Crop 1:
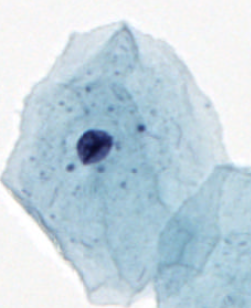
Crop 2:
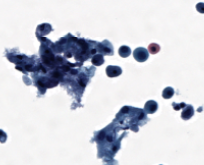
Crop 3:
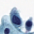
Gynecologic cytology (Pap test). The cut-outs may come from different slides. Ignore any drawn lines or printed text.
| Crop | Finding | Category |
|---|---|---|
| 1 | intermediate squamous cell(s) | normal cellular component |
| 2 | parabasal cell(s) | normal cellular component |
| 3 | squamous metaplasia | non-neoplastic finding |